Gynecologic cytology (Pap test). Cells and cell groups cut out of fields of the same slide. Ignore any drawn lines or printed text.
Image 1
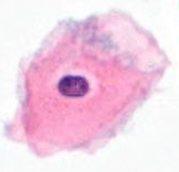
Interpretation: ASC-US.
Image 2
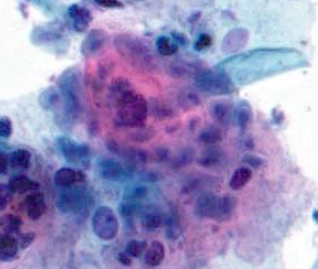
Trichomonas vaginalis.
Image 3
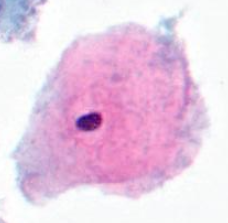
Read as superficial squamous cell(s).